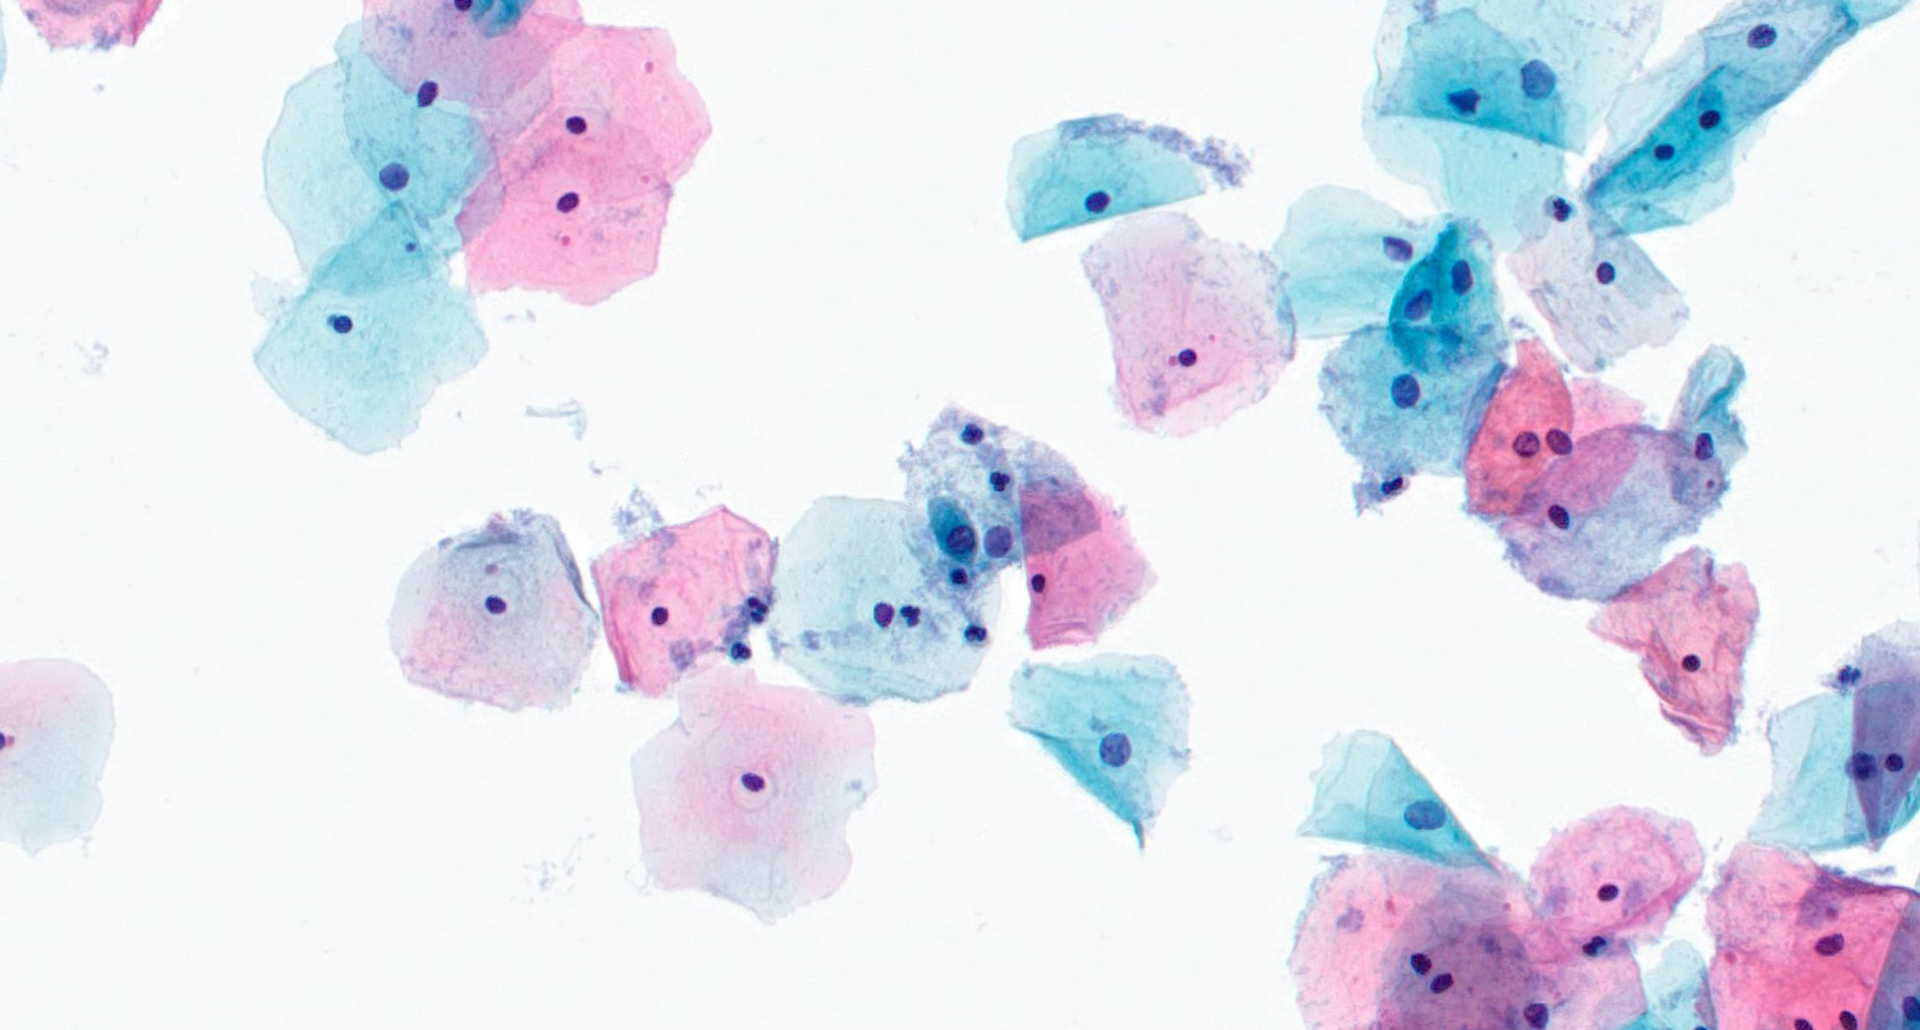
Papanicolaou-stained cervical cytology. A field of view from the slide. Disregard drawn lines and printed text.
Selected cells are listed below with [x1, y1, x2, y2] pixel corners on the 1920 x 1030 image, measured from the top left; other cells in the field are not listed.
- [228, 40, 514, 288]: intermediate squamous cell(s)
- [347, 491, 993, 938]: superficial squamous cell(s)
- [458, 4, 740, 329]: superficial squamous cell(s)
- [972, 81, 1317, 439]: superficial squamous cell(s)
- [997, 645, 1207, 859]: intermediate squamous cell(s)
- [1252, 164, 1586, 539]: superficial squamous cell(s)
- [1277, 710, 1525, 888]: intermediate squamous cell(s)
- [1579, 536, 1766, 773]: superficial squamous cell(s)